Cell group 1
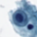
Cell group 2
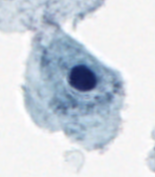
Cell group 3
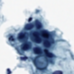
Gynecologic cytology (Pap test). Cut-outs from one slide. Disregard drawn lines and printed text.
{"cell_group_1": "parabasal cell(s)", "cell_group_2": "superficial squamous cell(s)", "cell_group_3": "parabasal cell(s)"}